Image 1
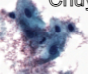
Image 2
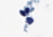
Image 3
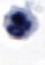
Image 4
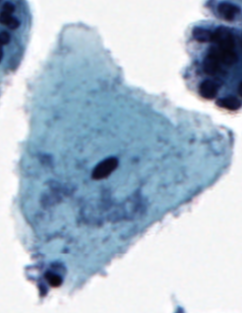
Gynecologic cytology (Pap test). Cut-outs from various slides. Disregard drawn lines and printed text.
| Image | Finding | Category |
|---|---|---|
| 1 | squamous metaplasia | non-neoplastic finding |
| 2 | polymorphonuclear neutrophil(s) | - |
| 3 | polymorphonuclear neutrophil(s) | - |
| 4 | superficial squamous cell(s) | normal cellular component |